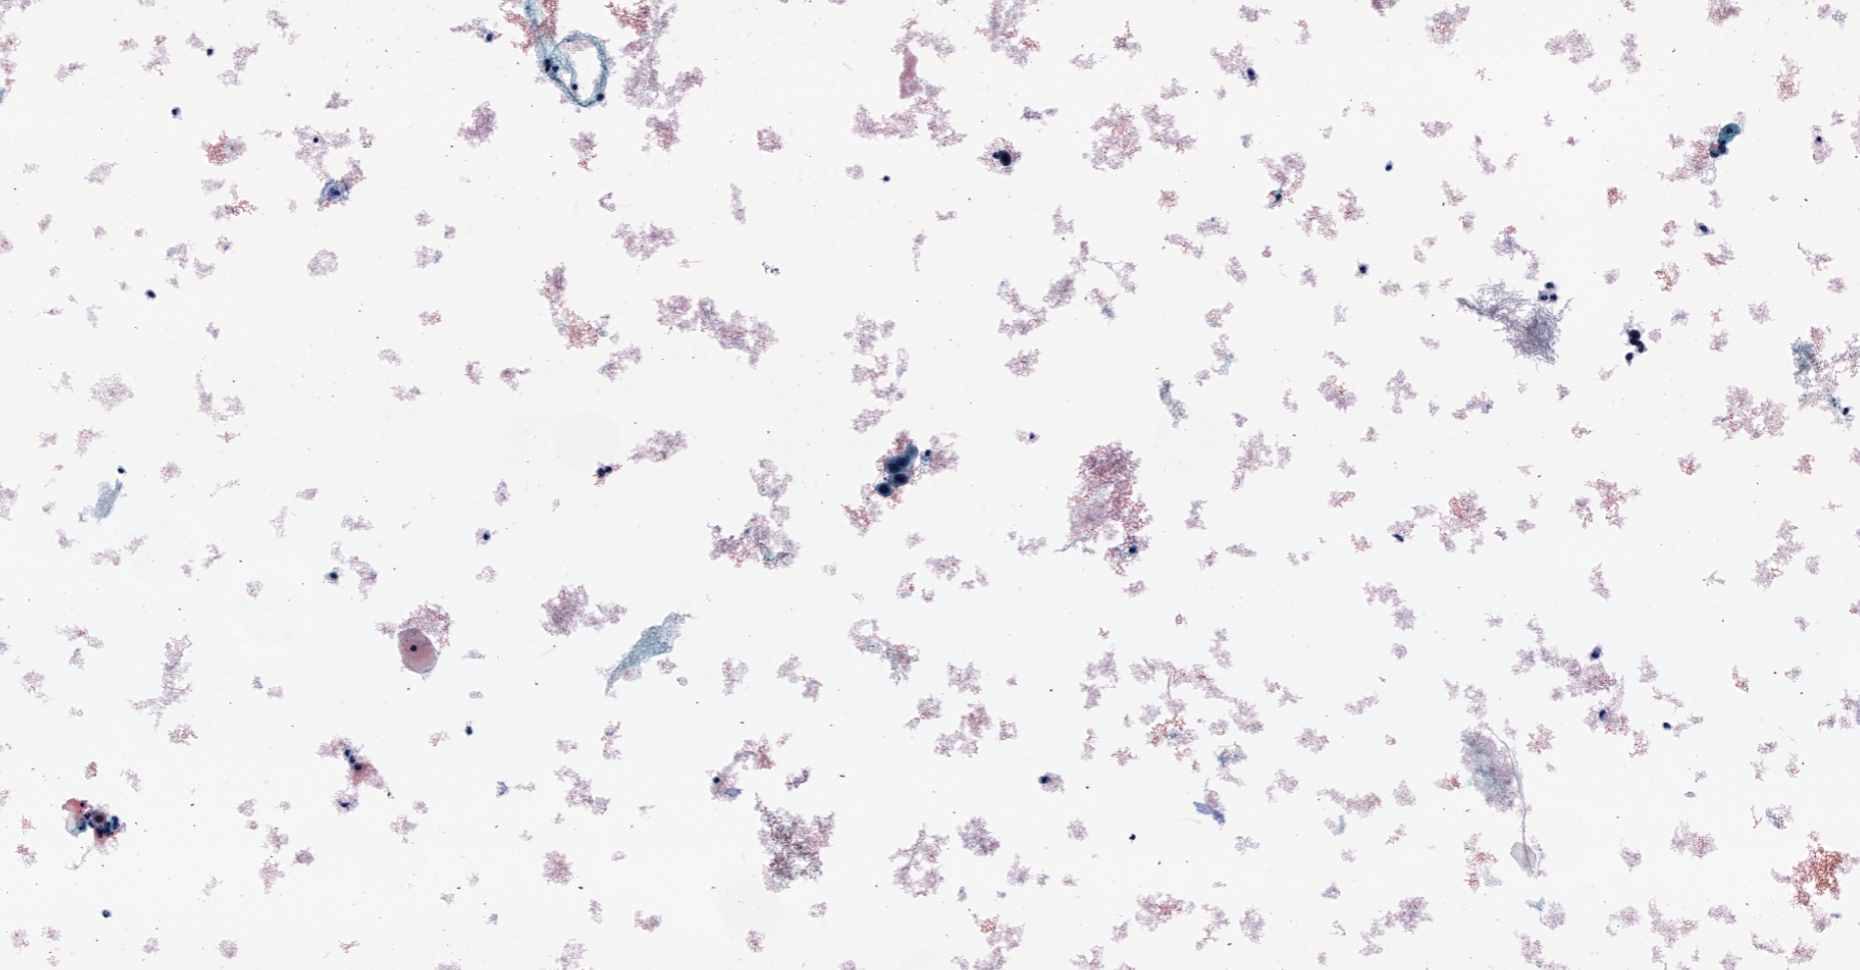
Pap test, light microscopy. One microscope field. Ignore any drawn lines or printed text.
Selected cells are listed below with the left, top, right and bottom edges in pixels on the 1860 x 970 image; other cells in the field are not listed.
- left=376, top=601, right=470, bottom=695: superficial squamous cell(s)
- left=1604, top=321, right=1654, bottom=369: atypical squamous cells, cannot exclude HSIL (ASC-H)